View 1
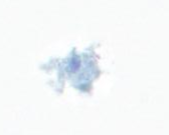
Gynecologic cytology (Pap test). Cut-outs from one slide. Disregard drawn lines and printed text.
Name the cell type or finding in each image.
Trichomonas vaginalis.
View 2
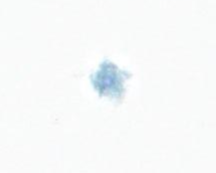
Trichomonas vaginalis.
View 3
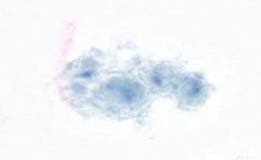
This shows Trichomonas vaginalis.
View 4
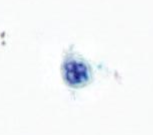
Neutrophil(s).
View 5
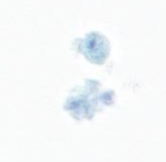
Read as Trichomonas vaginalis.
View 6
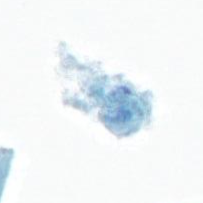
This shows Trichomonas vaginalis.